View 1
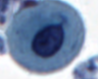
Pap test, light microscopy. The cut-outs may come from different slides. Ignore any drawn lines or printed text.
Finding: parabasal cell(s)
Category: normal cellular component
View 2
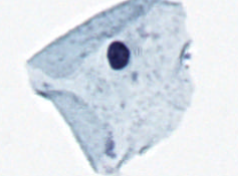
Finding: intermediate squamous cell(s)
Category: normal cellular component